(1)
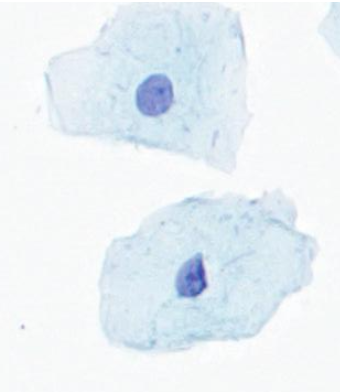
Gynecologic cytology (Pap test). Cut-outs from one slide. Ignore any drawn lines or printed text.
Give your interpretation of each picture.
The finding here is intermediate squamous cell(s).
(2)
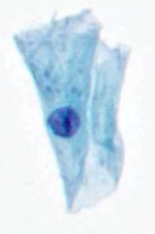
The finding here is ASC-US.
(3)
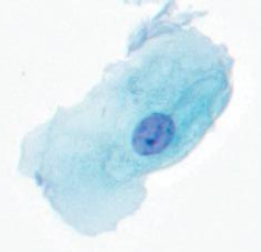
Read as intermediate squamous cell(s).
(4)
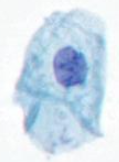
This shows ASC-US.
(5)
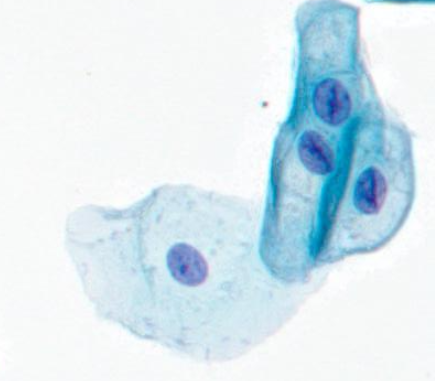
Read as intermediate squamous cell(s).